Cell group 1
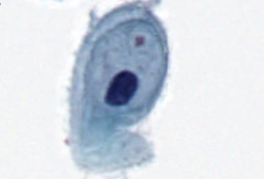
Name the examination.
Gynecologic cytology (Pap test).
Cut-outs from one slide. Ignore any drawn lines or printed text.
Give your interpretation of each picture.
Seen here: atypical squamous cells of undetermined significance (ASC-US) (category: epithelial cell abnormality, squamous).
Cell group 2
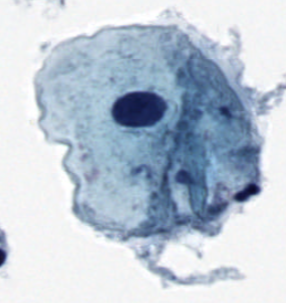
The finding here is intermediate squamous cell(s).
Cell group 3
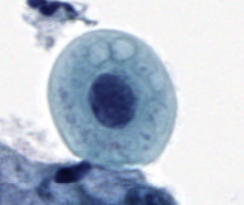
Parabasal cell(s).
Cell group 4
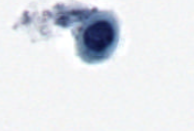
Interpretation: ASC-H.
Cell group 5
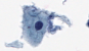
Intermediate squamous cell(s). Category: normal cellular component.
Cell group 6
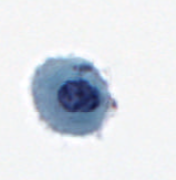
Read as ASC-H.